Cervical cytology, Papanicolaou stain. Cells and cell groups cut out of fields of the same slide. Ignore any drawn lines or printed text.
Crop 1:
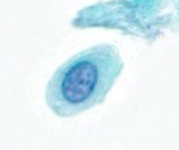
Read as squamous metaplasia.
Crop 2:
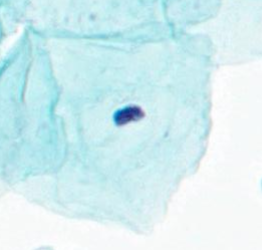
Interpretation: superficial squamous cell(s).
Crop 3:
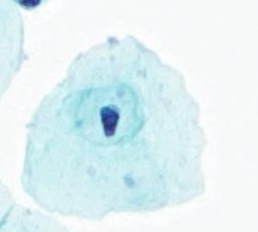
Seen here: superficial squamous cell(s) (category: normal cellular component).
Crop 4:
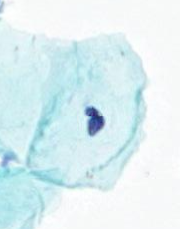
The finding here is superficial squamous cell(s).
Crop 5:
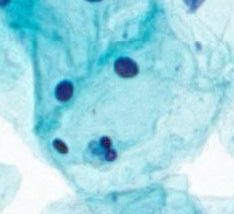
This shows superficial squamous cell(s).
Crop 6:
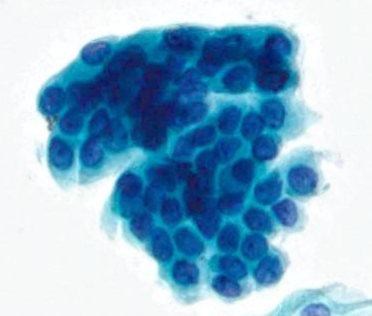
Interpretation: endocervical cell(s).
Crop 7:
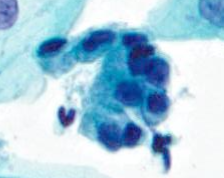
Read as endocervical cell(s).
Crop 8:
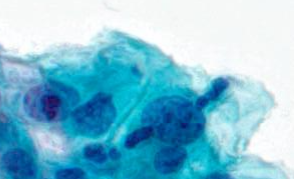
Interpretation: low-grade squamous intraepithelial lesion (LSIL).